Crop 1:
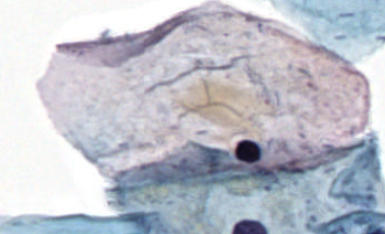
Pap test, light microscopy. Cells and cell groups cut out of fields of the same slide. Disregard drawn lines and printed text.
{"finding": "superficial squamous cell(s)", "category": "normal cellular component"}
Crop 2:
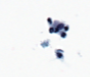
{"finding": "neutrophil(s)"}
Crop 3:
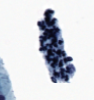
{"finding": "neutrophil(s)"}
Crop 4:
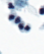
{"finding": "neutrophil(s)"}
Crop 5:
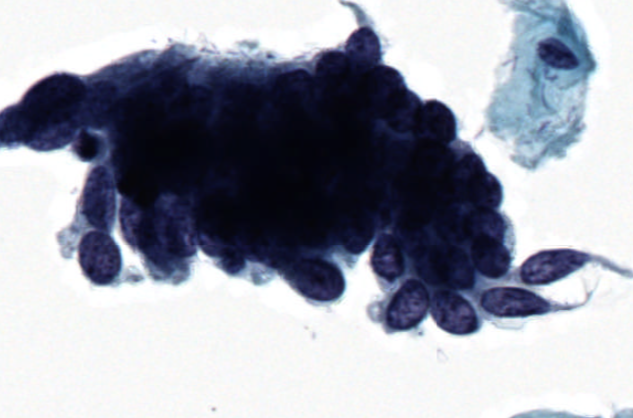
{"finding": "adenocarcinoma, NOS", "category": "epithelial cell abnormality, glandular"}